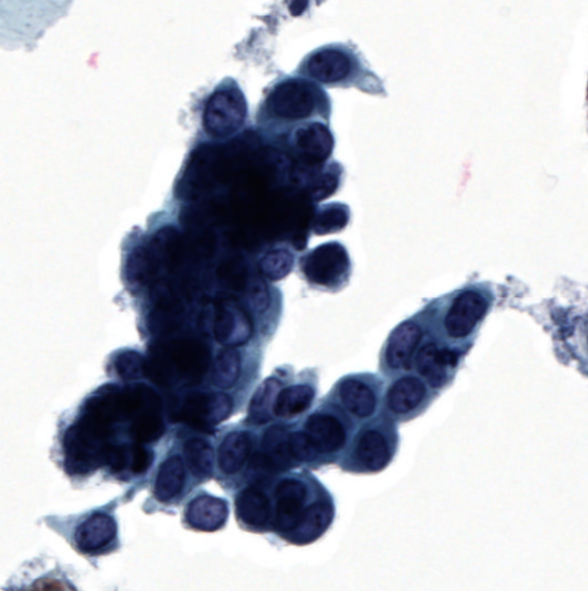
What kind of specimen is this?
Papanicolaou-stained cervical cytology.
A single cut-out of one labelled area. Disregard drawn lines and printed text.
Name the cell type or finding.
Seen here: high-grade squamous intraepithelial lesion (HSIL) (category: epithelial cell abnormality, squamous).